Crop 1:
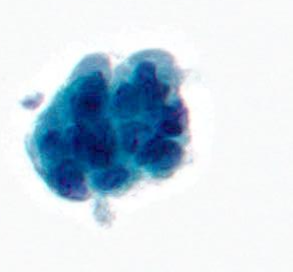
Cervical Pap test under the microscope.
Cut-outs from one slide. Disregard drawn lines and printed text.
{"finding": "endocervical cell(s)", "category": "normal cellular component"}
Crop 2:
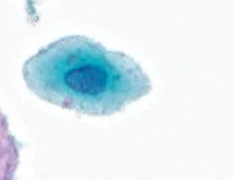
{"finding": "squamous metaplasia", "category": "non-neoplastic finding"}
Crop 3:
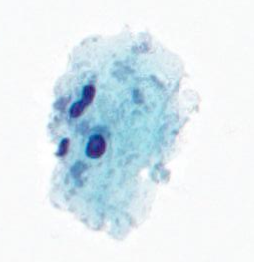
{"finding": "Gardnerella vaginalis", "category": "organism"}